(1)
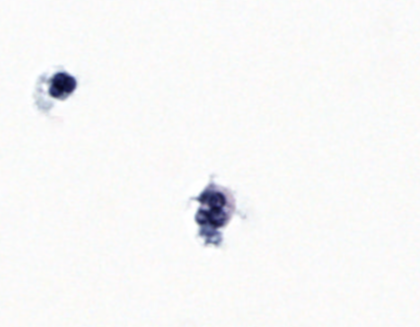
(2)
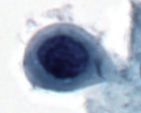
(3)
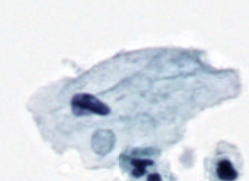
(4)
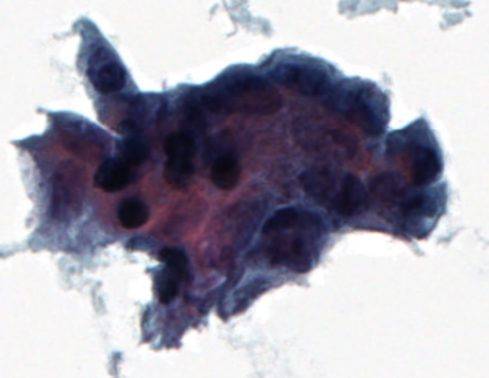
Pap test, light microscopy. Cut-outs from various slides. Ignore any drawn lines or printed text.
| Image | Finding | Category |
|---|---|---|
| 1 | polymorphonuclear neutrophil(s) | - |
| 2 | high-grade squamous intraepithelial lesion (HSIL) | epithelial cell abnormality, squamous |
| 3 | superficial squamous cell(s) | normal cellular component |
| 4 | endocervical glandular cell(s) | normal cellular component |